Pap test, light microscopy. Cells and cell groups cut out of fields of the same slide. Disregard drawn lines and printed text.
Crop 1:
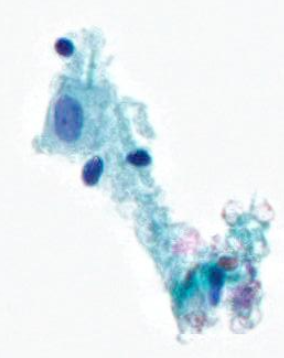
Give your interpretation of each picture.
Squamous metaplasia. Category: non-neoplastic finding.
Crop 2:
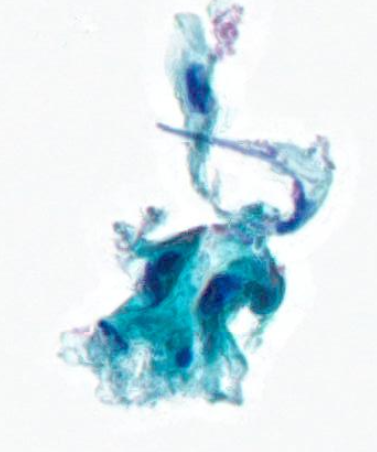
The finding here is squamous metaplasia.
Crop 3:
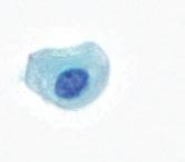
Squamous metaplasia. Category: non-neoplastic finding.
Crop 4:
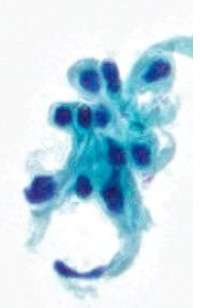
Seen here: squamous metaplasia (category: non-neoplastic finding).
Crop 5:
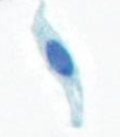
Seen here: squamous metaplasia (category: non-neoplastic finding).
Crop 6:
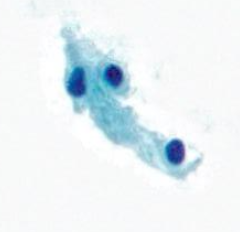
This shows squamous metaplasia.
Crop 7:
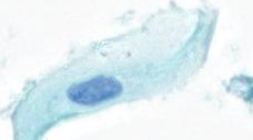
Seen here: squamous metaplasia (category: non-neoplastic finding).
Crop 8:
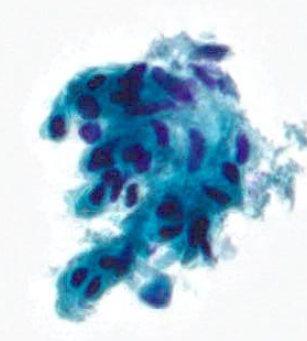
Read as squamous metaplasia.